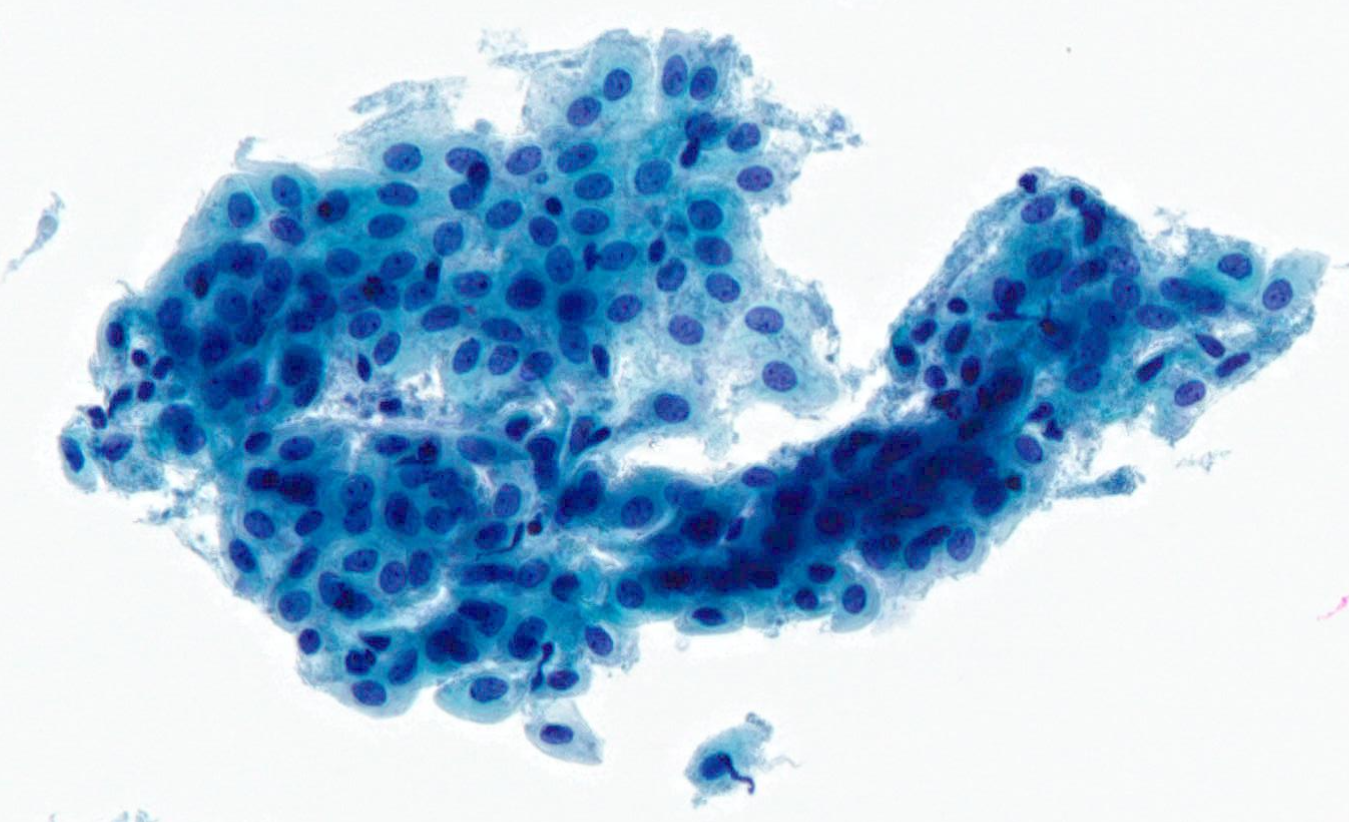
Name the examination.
Papanicolaou-stained cervical cytology.
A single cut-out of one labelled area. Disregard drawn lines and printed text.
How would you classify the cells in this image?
Parabasal cell(s). Category: normal cellular component.